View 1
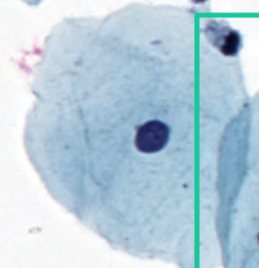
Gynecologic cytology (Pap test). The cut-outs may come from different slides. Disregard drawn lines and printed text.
Finding: intermediate squamous cell(s)
Category: normal cellular component
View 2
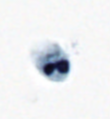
Finding: polymorphonuclear neutrophil(s)
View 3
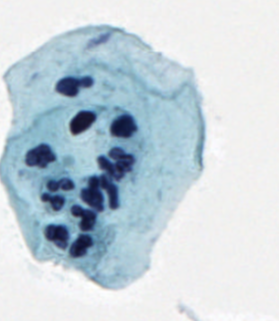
Finding: superficial squamous cell(s)
Category: normal cellular component
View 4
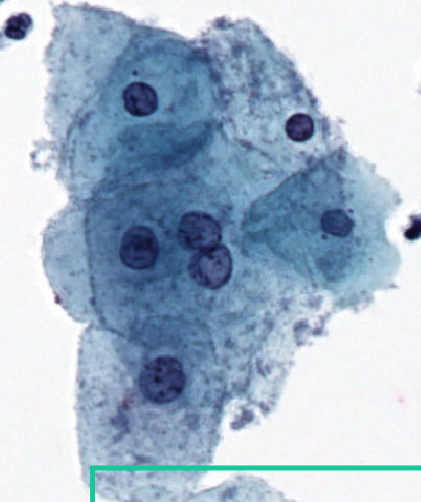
Finding: intermediate squamous cell(s)
Category: normal cellular component